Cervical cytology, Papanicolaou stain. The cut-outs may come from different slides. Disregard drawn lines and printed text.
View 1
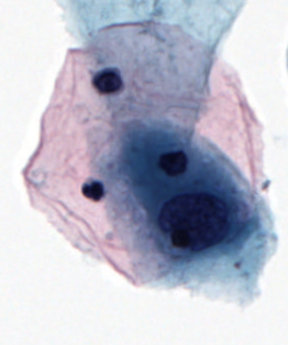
Interpretation: atypical squamous cells of undetermined significance (ASC-US).
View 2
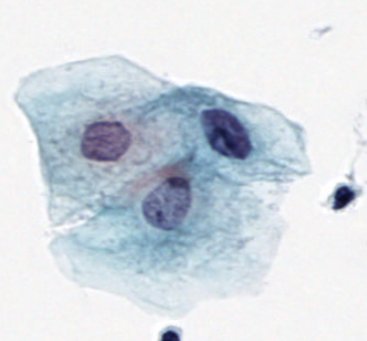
Interpretation: intermediate squamous cell(s).
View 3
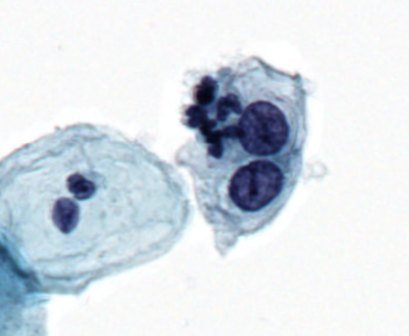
Low-grade squamous intraepithelial lesion (LSIL).